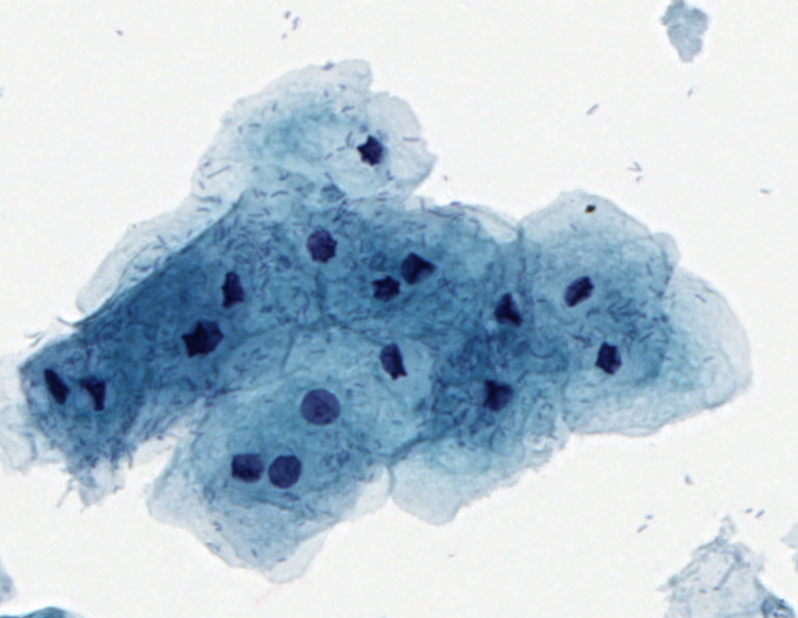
Cervical Pap test under the microscope.
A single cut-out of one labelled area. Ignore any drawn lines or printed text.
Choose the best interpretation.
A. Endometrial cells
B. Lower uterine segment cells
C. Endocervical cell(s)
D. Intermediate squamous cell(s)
D. Intermediate squamous cell(s)